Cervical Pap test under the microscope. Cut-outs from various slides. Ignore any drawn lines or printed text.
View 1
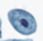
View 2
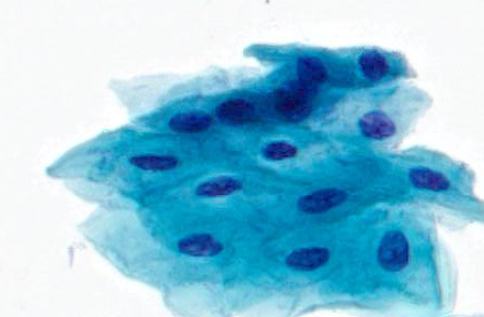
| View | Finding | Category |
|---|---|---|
| 1 | pregnancy-associated change | non-neoplastic finding |
| 2 | intermediate squamous cell(s) | normal cellular component |